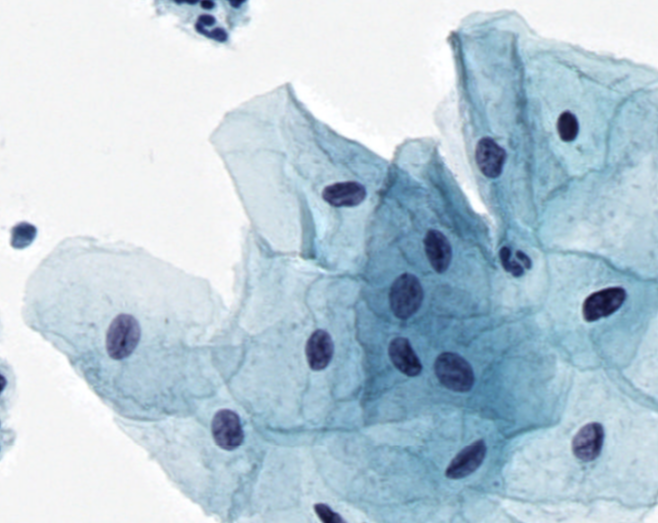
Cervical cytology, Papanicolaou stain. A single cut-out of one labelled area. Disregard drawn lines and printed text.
The finding here is intermediate squamous cell(s).